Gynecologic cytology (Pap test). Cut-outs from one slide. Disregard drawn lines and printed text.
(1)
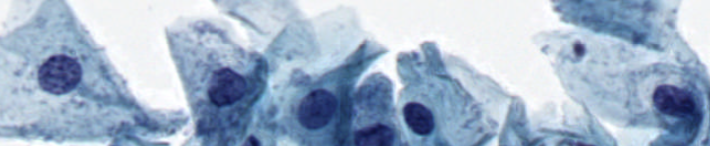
Finding: intermediate squamous cell(s)
Category: normal cellular component
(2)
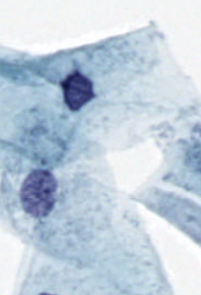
Finding: intermediate squamous cell(s)
Category: normal cellular component
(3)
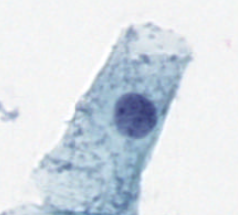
Finding: intermediate squamous cell(s)
Category: normal cellular component
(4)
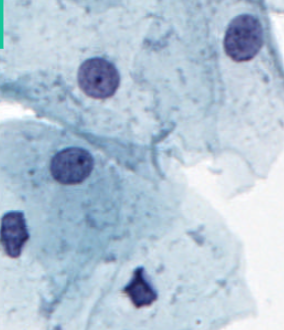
Finding: intermediate squamous cell(s)
Category: normal cellular component